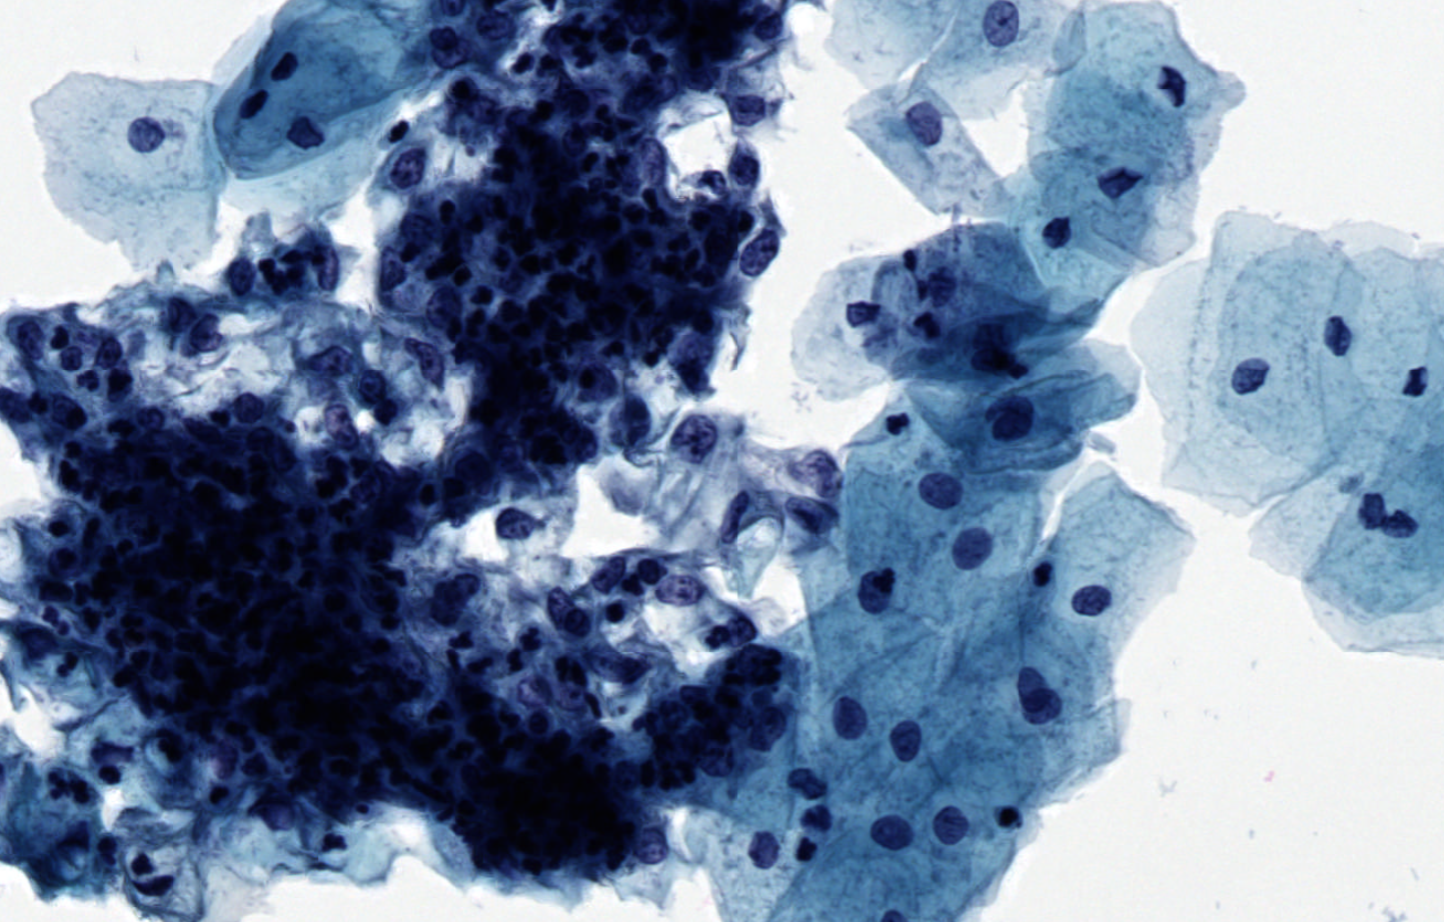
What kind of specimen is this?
Papanicolaou-stained cervical cytology.
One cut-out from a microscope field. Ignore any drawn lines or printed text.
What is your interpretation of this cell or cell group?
Seen here: intermediate squamous cell(s) (category: normal cellular component).